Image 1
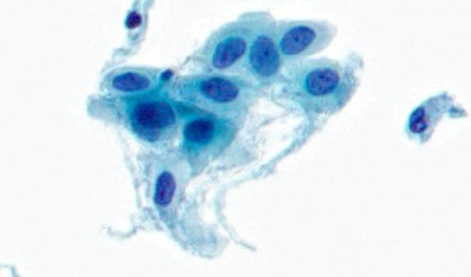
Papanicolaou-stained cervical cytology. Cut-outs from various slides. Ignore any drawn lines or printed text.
Finding: squamous metaplasia
Category: non-neoplastic finding
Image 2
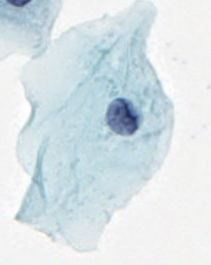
Finding: intermediate squamous cell(s)
Category: normal cellular component
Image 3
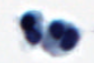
Finding: polymorphonuclear neutrophil(s)
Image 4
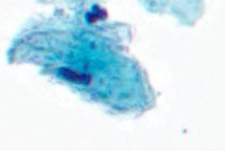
Finding: superficial squamous cell(s)
Category: normal cellular component
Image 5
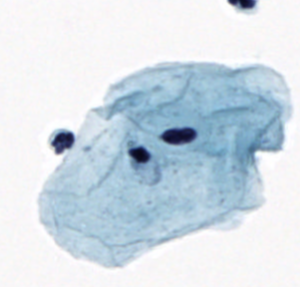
Finding: intermediate squamous cell(s)
Category: normal cellular component
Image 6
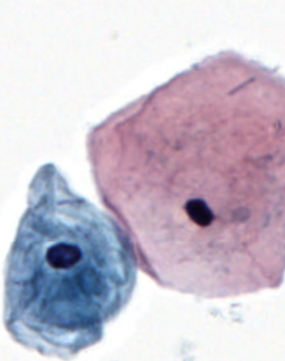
Finding: superficial squamous cell(s)
Category: normal cellular component